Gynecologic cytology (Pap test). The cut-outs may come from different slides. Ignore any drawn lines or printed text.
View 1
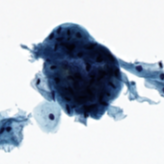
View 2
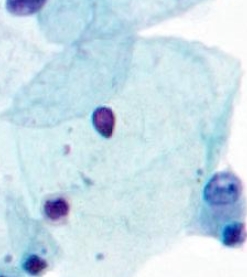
{"view_1": "squamous cell(s) with repair", "view_2": "superficial squamous cell(s)"}